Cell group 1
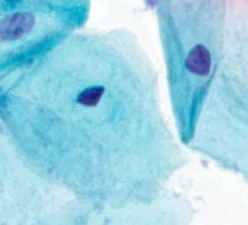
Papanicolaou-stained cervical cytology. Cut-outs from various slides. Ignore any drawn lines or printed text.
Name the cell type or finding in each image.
The finding here is superficial squamous cell(s).
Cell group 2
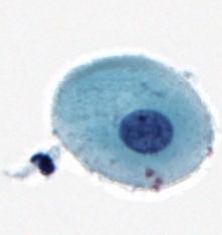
Seen here: parabasal cell(s) (category: normal cellular component).
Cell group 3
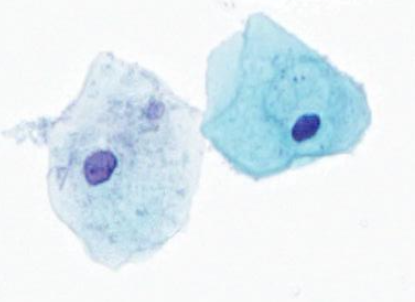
This shows intermediate squamous cell(s).
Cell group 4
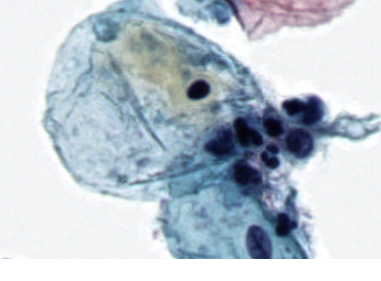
Read as intermediate squamous cell(s).
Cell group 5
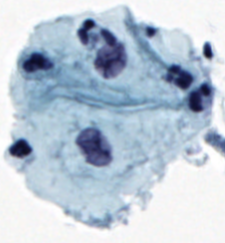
Intermediate squamous cell(s).